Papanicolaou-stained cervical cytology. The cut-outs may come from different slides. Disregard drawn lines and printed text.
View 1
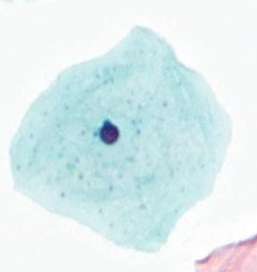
The finding here is superficial squamous cell(s).
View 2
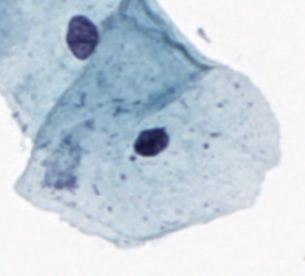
Superficial squamous cell(s). Category: normal cellular component.
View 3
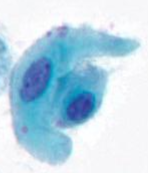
This shows squamous metaplasia.
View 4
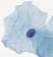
Interpretation: intermediate squamous cell(s).
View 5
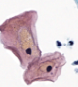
The finding here is superficial squamous cell(s).